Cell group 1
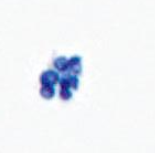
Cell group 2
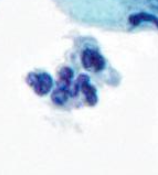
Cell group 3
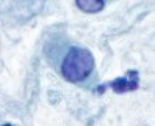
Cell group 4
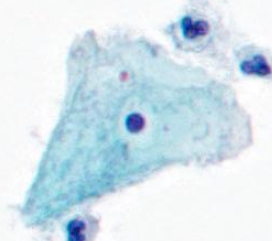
Cervical Pap test under the microscope.
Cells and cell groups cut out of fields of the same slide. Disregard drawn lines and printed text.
Cell group 1: polymorphonuclear neutrophil(s)
Cell group 2: polymorphonuclear neutrophil(s)
Cell group 3: endocervical glandular cell(s)
Cell group 4: superficial squamous cell(s)